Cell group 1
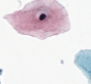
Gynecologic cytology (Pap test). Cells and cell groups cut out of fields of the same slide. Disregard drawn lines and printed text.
Superficial squamous cell(s).
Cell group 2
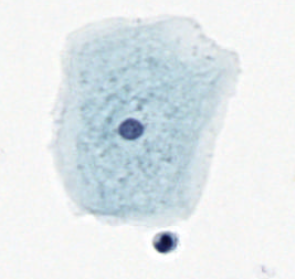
This shows superficial squamous cell(s).
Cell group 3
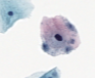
Interpretation: superficial squamous cell(s).
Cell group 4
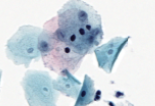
The finding here is superficial squamous cell(s).